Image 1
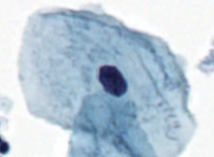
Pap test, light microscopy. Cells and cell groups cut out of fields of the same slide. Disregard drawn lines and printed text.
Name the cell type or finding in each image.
This shows intermediate squamous cell(s).
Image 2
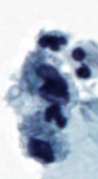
The finding here is polymorphonuclear neutrophil(s).
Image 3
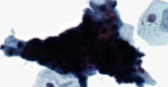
Read as polymorphonuclear neutrophil(s).
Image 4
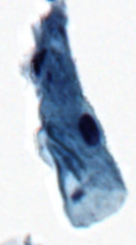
The finding here is superficial squamous cell(s).